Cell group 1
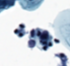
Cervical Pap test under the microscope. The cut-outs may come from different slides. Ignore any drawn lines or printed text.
Interpretation: polymorphonuclear neutrophil(s).
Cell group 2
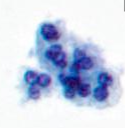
This shows polymorphonuclear neutrophil(s).
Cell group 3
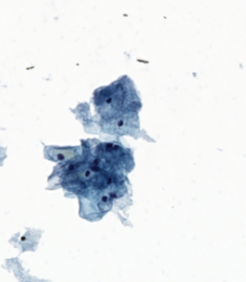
Interpretation: Gardnerella vaginalis.
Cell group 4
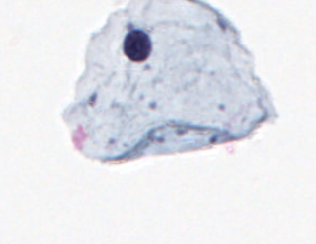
Intermediate squamous cell(s).
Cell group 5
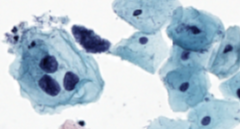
Low-grade squamous intraepithelial lesion (LSIL). Category: epithelial cell abnormality, squamous.